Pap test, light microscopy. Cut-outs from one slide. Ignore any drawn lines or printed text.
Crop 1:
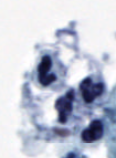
The finding here is polymorphonuclear neutrophil(s).
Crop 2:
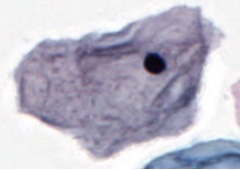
The finding here is superficial squamous cell(s).
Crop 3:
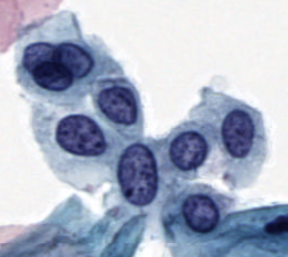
Seen here: high-grade squamous intraepithelial lesion (HSIL) (category: epithelial cell abnormality, squamous).
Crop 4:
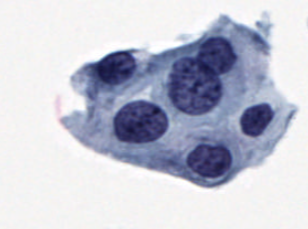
Interpretation: high-grade squamous intraepithelial lesion (HSIL).